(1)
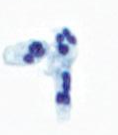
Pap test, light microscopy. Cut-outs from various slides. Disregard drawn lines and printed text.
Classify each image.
This shows polymorphonuclear neutrophil(s).
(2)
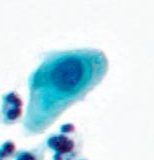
Read as squamous metaplasia.
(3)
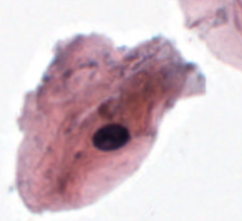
Read as superficial squamous cell(s).
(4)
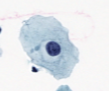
The finding here is atypical squamous cells of undetermined significance (ASC-US).
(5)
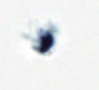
Read as polymorphonuclear neutrophil(s).
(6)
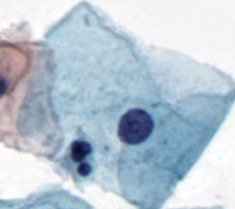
Intermediate squamous cell(s). Category: normal cellular component.